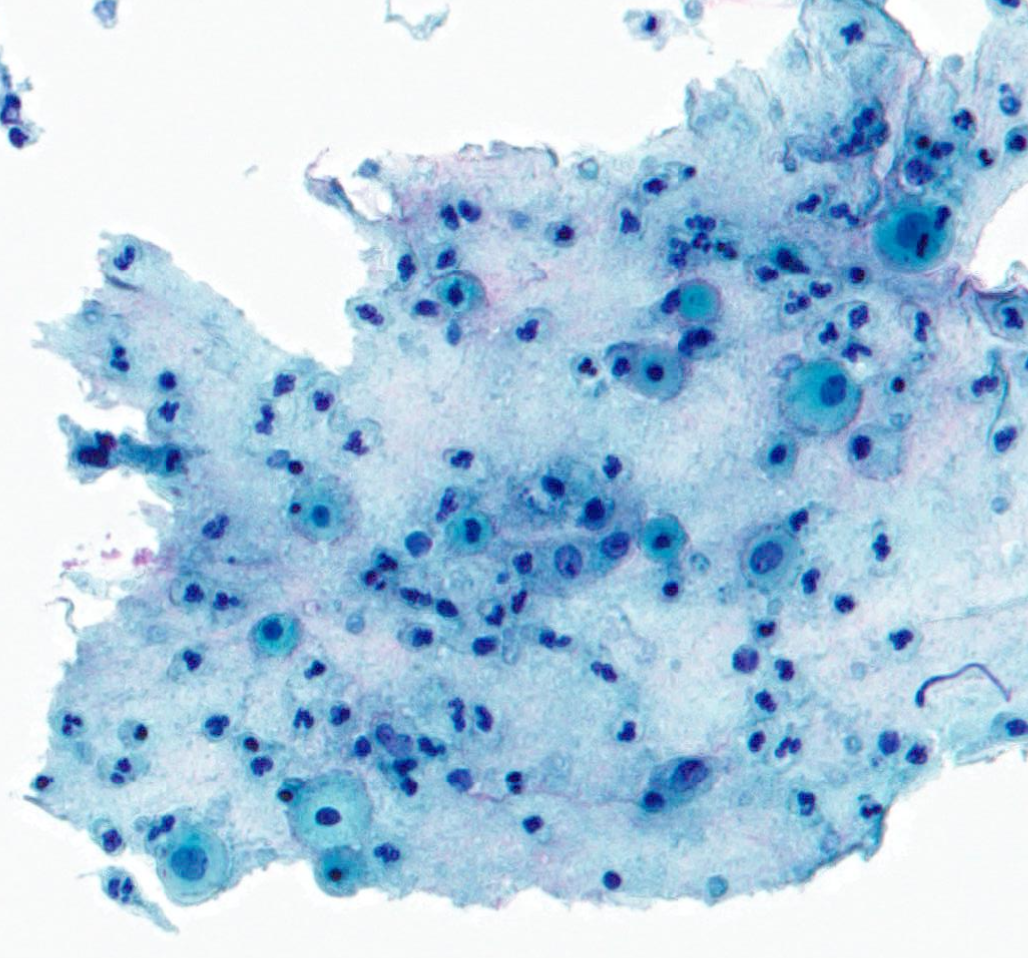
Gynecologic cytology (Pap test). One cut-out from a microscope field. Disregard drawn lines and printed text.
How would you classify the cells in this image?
Parabasal cell(s).